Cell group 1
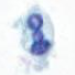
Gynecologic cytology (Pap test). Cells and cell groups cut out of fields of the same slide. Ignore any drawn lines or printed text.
This shows neutrophil(s).
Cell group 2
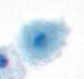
Trichomonas vaginalis.